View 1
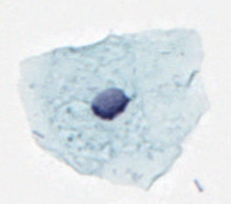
Papanicolaou-stained cervical cytology.
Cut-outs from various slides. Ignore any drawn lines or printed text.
{"finding": "intermediate squamous cell(s)", "category": "normal cellular component"}
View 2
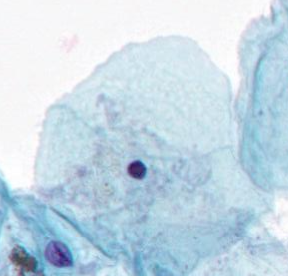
{"finding": "superficial squamous cell(s)", "category": "normal cellular component"}
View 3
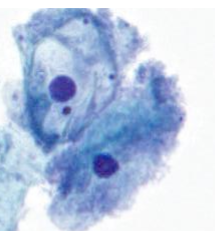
{"finding": "Gardnerella vaginalis", "category": "organism"}
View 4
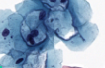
{"finding": "LSIL", "category": "epithelial cell abnormality, squamous"}
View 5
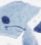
{"finding": "Candida spp.", "category": "organism"}